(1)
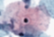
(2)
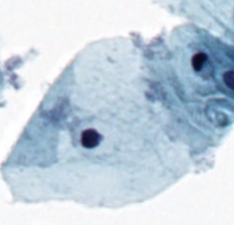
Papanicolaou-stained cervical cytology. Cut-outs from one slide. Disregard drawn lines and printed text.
Image 1: superficial squamous cell(s)
Image 2: superficial squamous cell(s)